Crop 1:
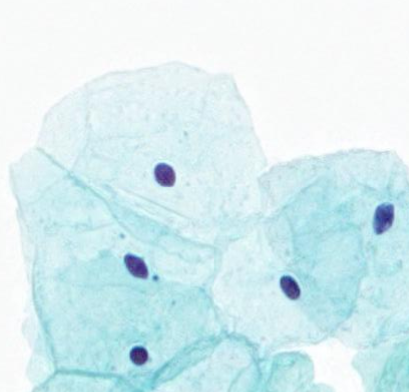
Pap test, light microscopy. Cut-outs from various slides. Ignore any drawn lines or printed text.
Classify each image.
Superficial squamous cell(s).
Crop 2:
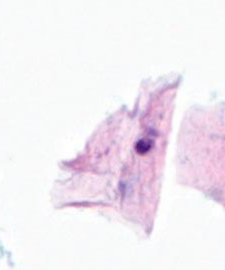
Seen here: superficial squamous cell(s) (category: normal cellular component).
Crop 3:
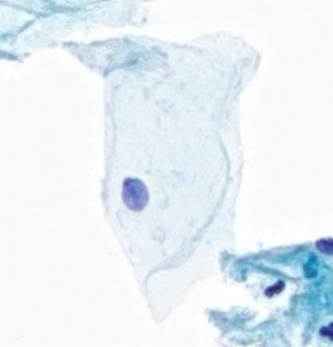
Interpretation: intermediate squamous cell(s).
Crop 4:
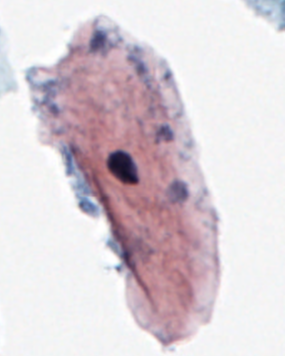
Read as superficial squamous cell(s).
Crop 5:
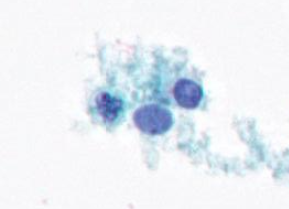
Atypical endocervical cells, NOS. Category: epithelial cell abnormality, glandular.